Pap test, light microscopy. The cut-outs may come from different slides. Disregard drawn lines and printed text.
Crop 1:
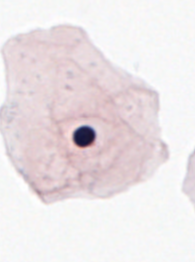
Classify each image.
Read as superficial squamous cell(s).
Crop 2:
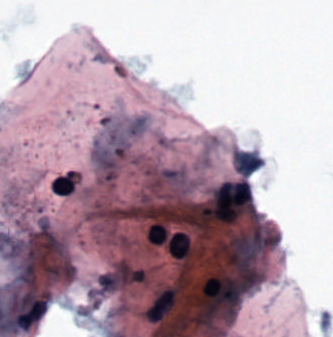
Superficial squamous cell(s).
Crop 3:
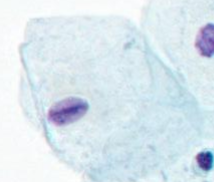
Read as intermediate squamous cell(s).
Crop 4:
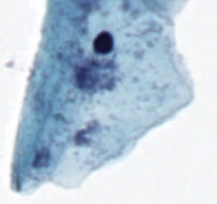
Read as superficial squamous cell(s).
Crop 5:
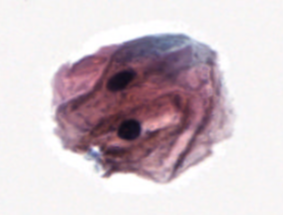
Superficial squamous cell(s). Category: normal cellular component.